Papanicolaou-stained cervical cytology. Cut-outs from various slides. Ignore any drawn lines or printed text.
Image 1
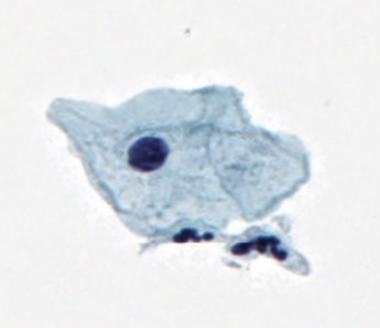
Finding: intermediate squamous cell(s)
Category: normal cellular component
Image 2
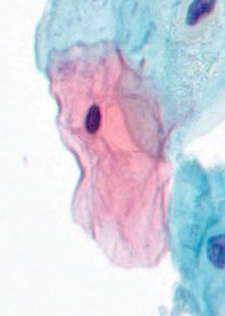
Finding: superficial squamous cell(s)
Category: normal cellular component
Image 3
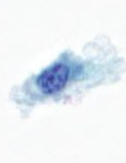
Finding: intermediate squamous cell(s)
Category: normal cellular component
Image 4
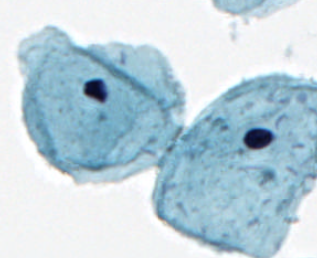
Finding: intermediate squamous cell(s)
Category: normal cellular component
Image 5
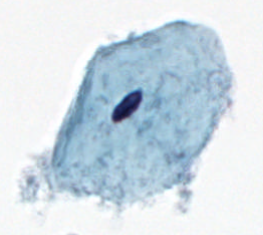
Finding: superficial squamous cell(s)
Category: normal cellular component
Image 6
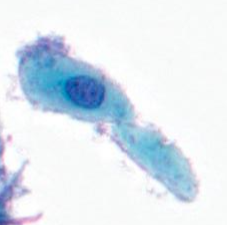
Finding: squamous metaplasia
Category: non-neoplastic finding